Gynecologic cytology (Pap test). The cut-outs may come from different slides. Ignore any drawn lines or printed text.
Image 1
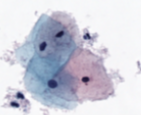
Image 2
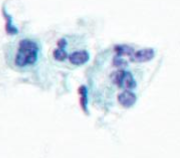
Image 1: intermediate squamous cell(s)
Image 2: polymorphonuclear neutrophil(s)